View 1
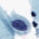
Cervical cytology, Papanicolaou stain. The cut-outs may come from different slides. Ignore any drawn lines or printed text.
Atypical squamous cells, cannot exclude HSIL (ASC-H).
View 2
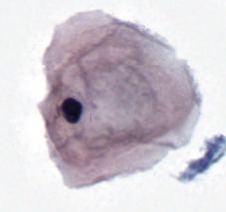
Superficial squamous cell(s).
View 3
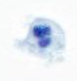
Interpretation: polymorphonuclear neutrophil(s).
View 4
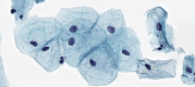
The finding here is superficial squamous cell(s).
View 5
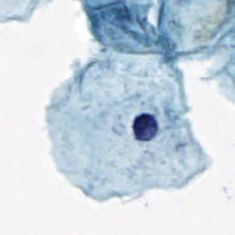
Interpretation: intermediate squamous cell(s).